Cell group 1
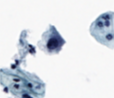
Gynecologic cytology (Pap test).
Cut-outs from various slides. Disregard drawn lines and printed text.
Read as low-grade squamous intraepithelial lesion (LSIL).
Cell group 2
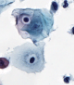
The finding here is squamous cell(s) with a perinuclear halo.
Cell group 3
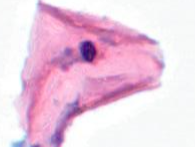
Read as superficial squamous cell(s).